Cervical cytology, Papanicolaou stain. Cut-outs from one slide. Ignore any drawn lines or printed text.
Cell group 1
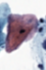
Finding: superficial squamous cell(s)
Category: normal cellular component
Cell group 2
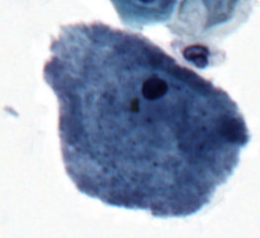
Finding: shift in flora suggestive of bacterial vaginosis
Category: organism
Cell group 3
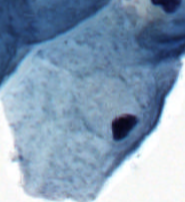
Finding: superficial squamous cell(s)
Category: normal cellular component